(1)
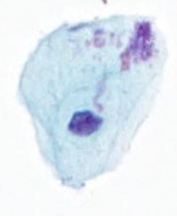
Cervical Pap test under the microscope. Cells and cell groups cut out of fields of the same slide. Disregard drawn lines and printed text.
Finding: intermediate squamous cell(s)
Category: normal cellular component
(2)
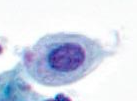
Finding: atypical squamous cells, cannot exclude HSIL (ASC-H)
Category: epithelial cell abnormality, squamous
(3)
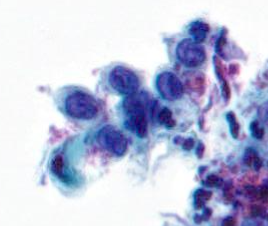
Finding: high-grade squamous intraepithelial lesion (HSIL)
Category: epithelial cell abnormality, squamous